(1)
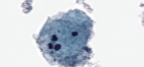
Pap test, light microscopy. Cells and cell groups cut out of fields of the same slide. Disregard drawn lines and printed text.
Finding: superficial squamous cell(s)
Category: normal cellular component
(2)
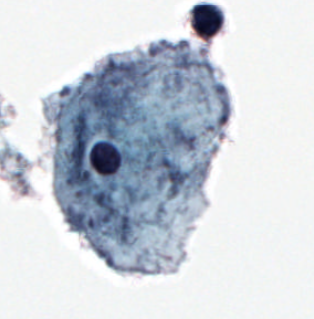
Finding: intermediate squamous cell(s)
Category: normal cellular component
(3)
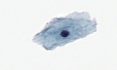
Finding: intermediate squamous cell(s)
Category: normal cellular component
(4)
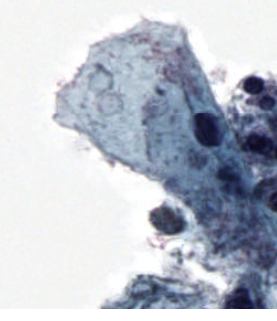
Finding: intermediate squamous cell(s)
Category: normal cellular component
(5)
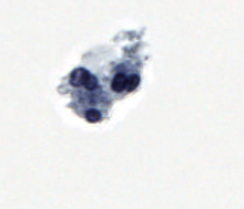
Finding: polymorphonuclear neutrophil(s)